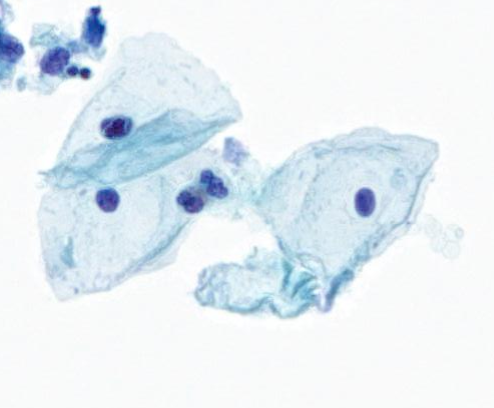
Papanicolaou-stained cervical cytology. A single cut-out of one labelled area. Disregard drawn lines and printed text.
Read as intermediate squamous cell(s).